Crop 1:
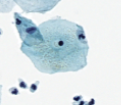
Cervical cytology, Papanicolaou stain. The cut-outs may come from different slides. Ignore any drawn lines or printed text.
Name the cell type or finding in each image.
Superficial squamous cell(s).
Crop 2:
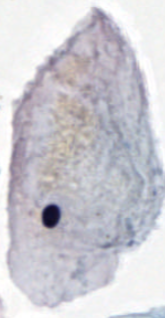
Read as superficial squamous cell(s).
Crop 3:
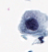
The finding here is atypical squamous cells, cannot exclude HSIL (ASC-H).
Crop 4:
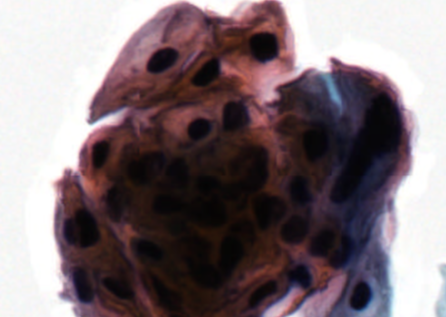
The finding here is LSIL.